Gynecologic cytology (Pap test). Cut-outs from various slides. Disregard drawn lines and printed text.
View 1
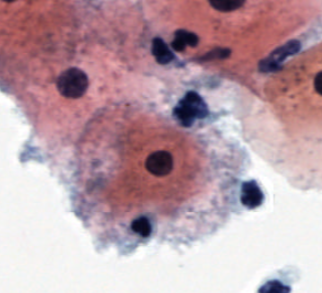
Finding: shift in flora suggestive of bacterial vaginosis
Category: organism
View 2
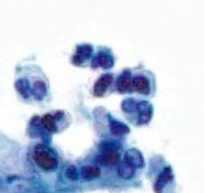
Finding: neutrophil(s)
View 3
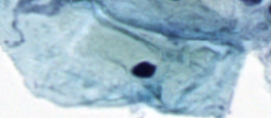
Finding: superficial squamous cell(s)
Category: normal cellular component
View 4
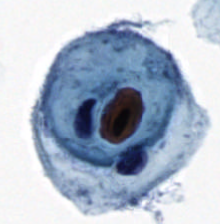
Finding: keratotic change
Category: non-neoplastic finding
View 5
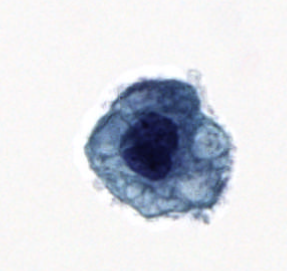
Finding: LSIL
Category: epithelial cell abnormality, squamous